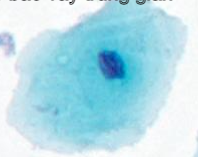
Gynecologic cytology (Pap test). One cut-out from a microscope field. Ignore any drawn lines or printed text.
Read as intermediate squamous cell(s).